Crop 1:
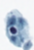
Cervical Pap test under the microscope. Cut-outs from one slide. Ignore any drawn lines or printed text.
Read as squamous cell(s) with a perinuclear halo.
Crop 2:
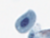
Parabasal cell(s).
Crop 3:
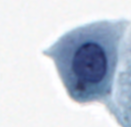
The finding here is squamous metaplasia.
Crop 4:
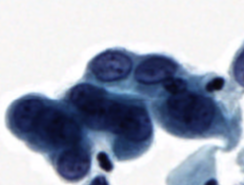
Read as endometrial cells.
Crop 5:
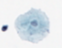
Read as squamous cell(s) with a perinuclear halo.